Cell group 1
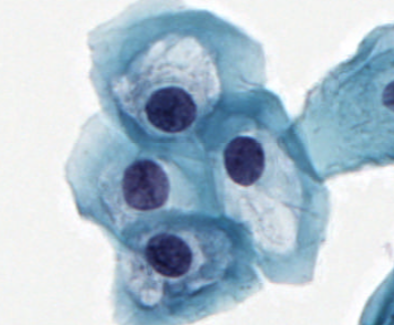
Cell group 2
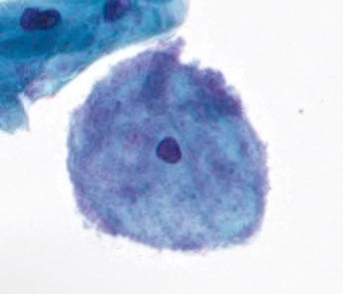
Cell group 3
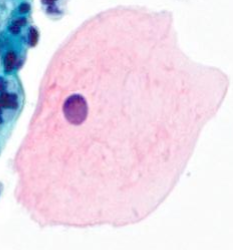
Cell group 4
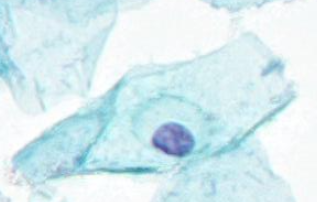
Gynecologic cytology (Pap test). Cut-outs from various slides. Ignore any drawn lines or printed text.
Cell group 1: low-grade squamous intraepithelial lesion (LSIL)
Cell group 2: Gardnerella vaginalis
Cell group 3: superficial squamous cell(s)
Cell group 4: superficial squamous cell(s)